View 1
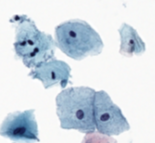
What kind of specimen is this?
Pap test, light microscopy.
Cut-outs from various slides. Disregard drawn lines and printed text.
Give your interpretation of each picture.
Intermediate squamous cell(s).
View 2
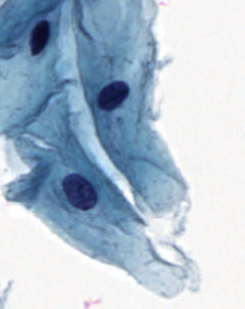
Intermediate squamous cell(s). Category: normal cellular component.
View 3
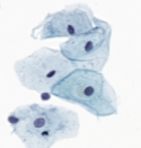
The finding here is intermediate squamous cell(s).
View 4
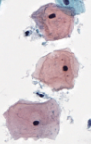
Superficial squamous cell(s).
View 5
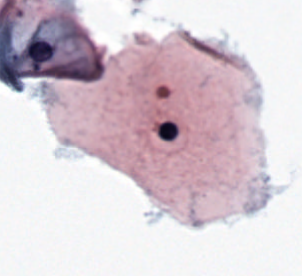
The finding here is superficial squamous cell(s).
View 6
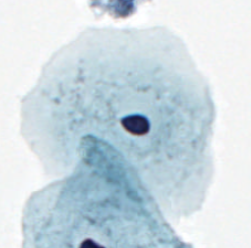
Read as superficial squamous cell(s).
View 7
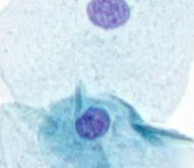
Intermediate squamous cell(s). Category: normal cellular component.
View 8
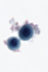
Basal cell(s).